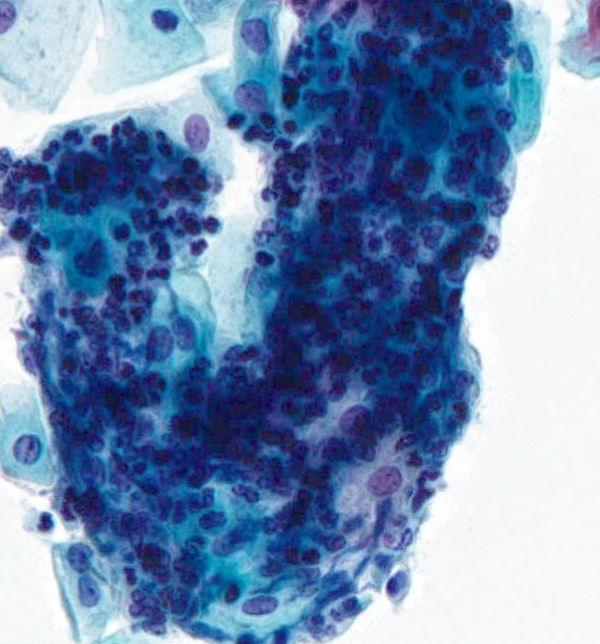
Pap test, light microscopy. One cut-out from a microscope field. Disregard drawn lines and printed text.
This shows polymorphonuclear neutrophil(s).